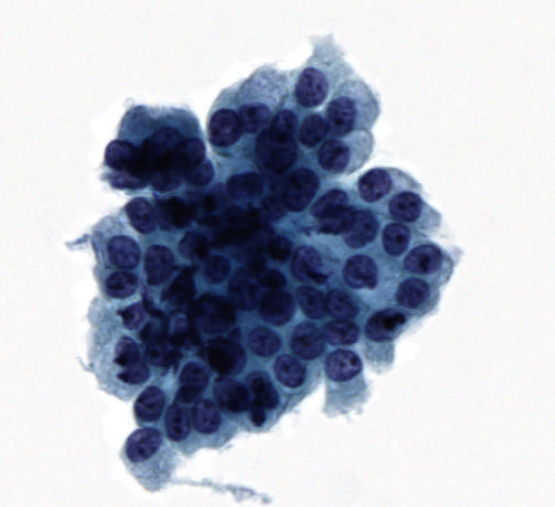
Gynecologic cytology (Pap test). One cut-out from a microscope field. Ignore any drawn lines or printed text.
Read as endocervical glandular cell(s).